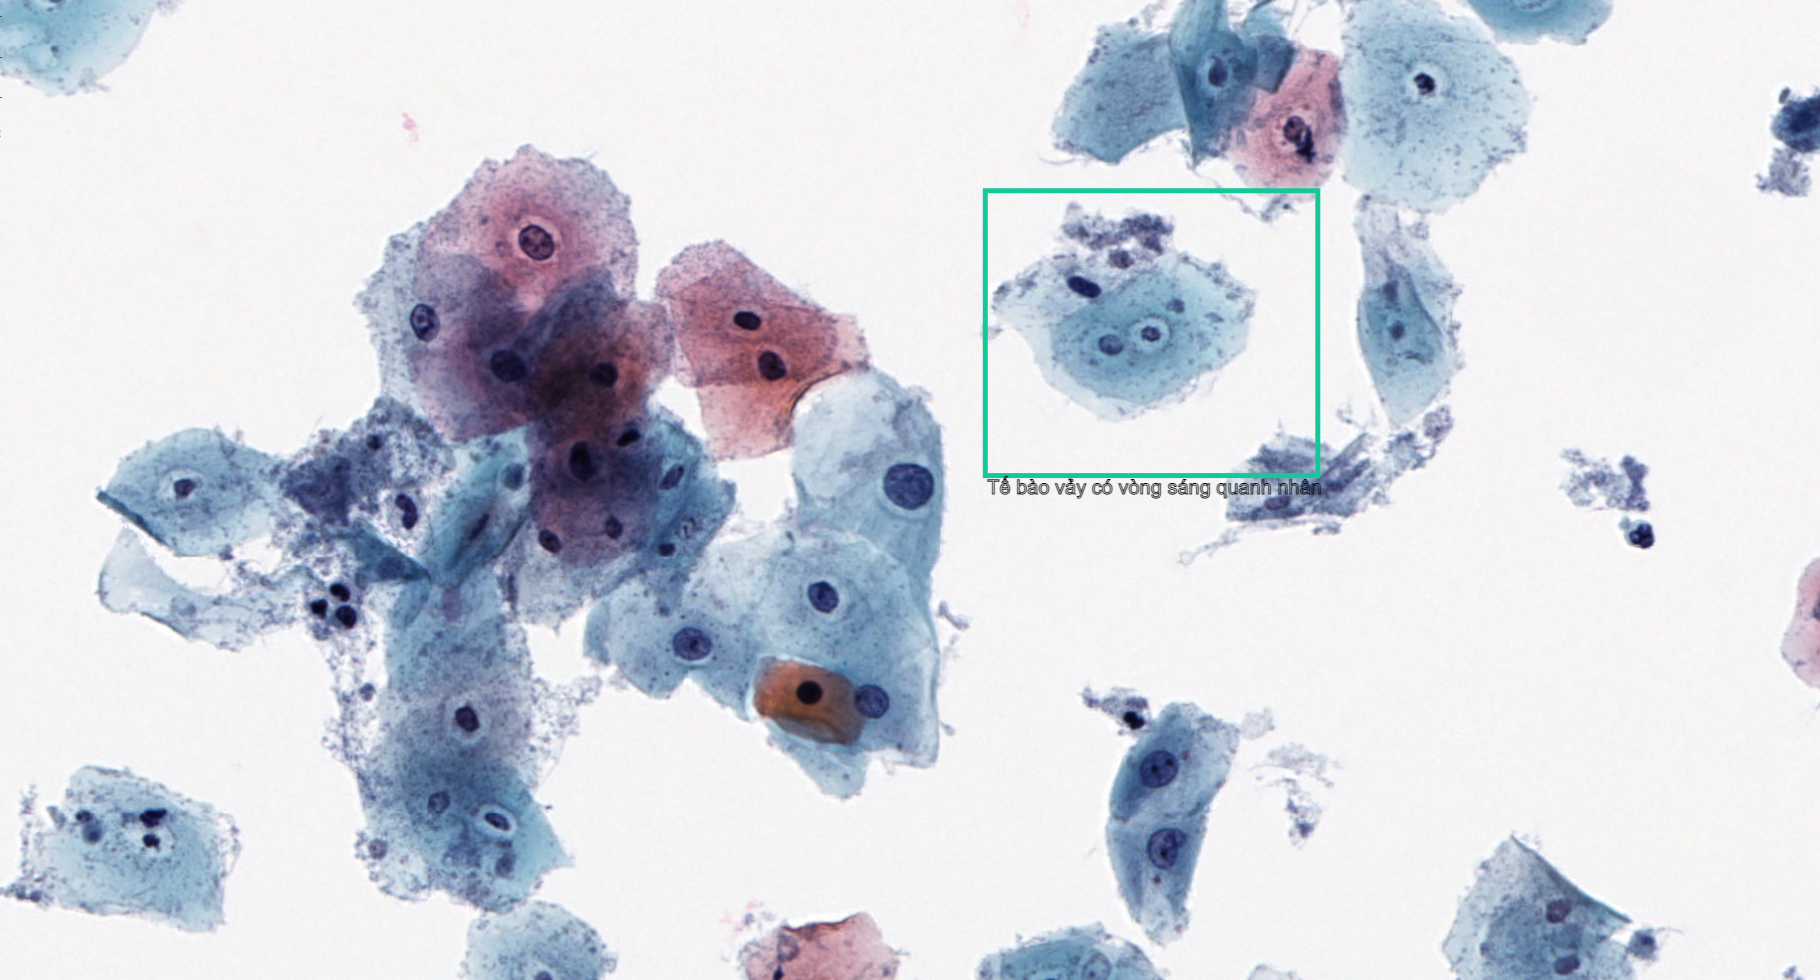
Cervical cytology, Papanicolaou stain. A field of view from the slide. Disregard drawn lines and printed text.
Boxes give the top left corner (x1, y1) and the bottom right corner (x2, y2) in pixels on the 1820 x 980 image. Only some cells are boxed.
1. Squamous cell(s) with a perinuclear halo: x1=23, y1=323, x2=352, y2=625
2. Squamous cell(s) with a perinuclear halo: x1=294, y1=667, x2=697, y2=963
3. Squamous cell(s) with a perinuclear halo: x1=985, y1=191, x2=1318, y2=476